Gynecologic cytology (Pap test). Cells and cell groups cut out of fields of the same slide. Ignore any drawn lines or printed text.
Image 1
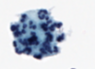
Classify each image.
The finding here is polymorphonuclear neutrophil(s).
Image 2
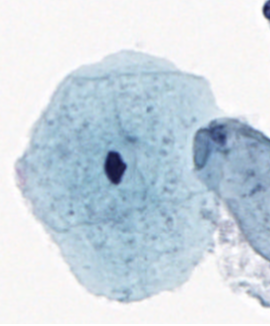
Interpretation: superficial squamous cell(s).
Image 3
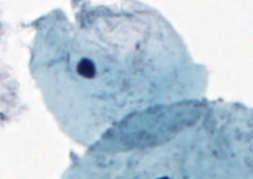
This shows superficial squamous cell(s).
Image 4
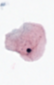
Superficial squamous cell(s).
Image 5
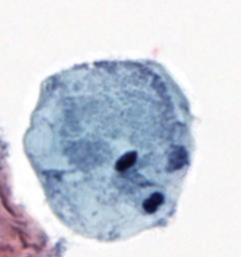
The finding here is superficial squamous cell(s).
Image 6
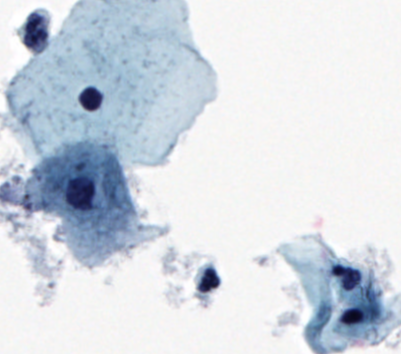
Seen here: intermediate squamous cell(s) (category: normal cellular component).